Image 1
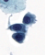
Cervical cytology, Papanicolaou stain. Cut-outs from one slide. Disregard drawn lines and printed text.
High-grade squamous intraepithelial lesion (HSIL).
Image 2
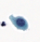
Atypical squamous cells, cannot exclude HSIL (ASC-H).
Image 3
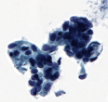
Interpretation: high-grade squamous intraepithelial lesion (HSIL).
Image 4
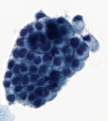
Endocervical glandular cell(s).
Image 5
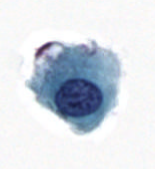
The finding here is atypical squamous cells, cannot exclude HSIL (ASC-H).